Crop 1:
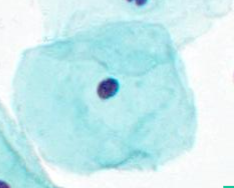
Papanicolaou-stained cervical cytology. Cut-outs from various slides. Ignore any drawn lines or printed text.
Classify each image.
This shows superficial squamous cell(s).
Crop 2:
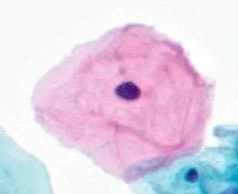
Seen here: superficial squamous cell(s) (category: normal cellular component).
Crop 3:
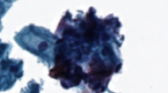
This shows Gardnerella vaginalis.
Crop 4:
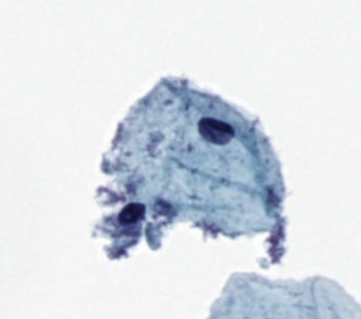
Seen here: intermediate squamous cell(s) (category: normal cellular component).
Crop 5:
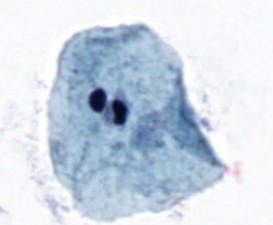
Superficial squamous cell(s). Category: normal cellular component.
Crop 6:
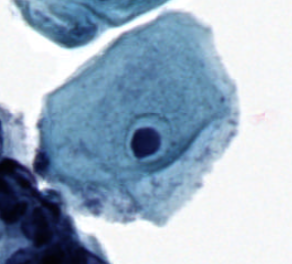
Read as squamous cell(s) with a perinuclear halo.
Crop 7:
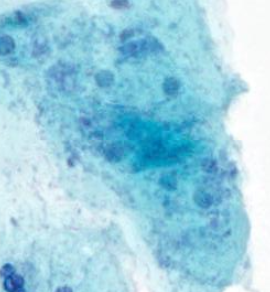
The finding here is Gardnerella vaginalis.
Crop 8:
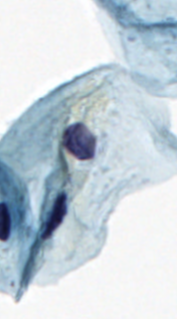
Intermediate squamous cell(s). Category: normal cellular component.